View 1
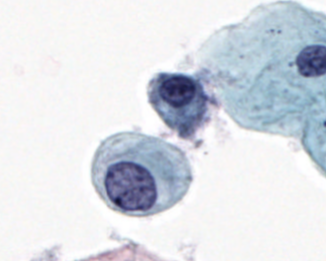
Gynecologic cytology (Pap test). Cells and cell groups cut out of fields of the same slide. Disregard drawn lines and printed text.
Squamous metaplasia.
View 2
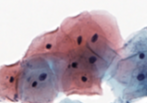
Read as superficial squamous cell(s).
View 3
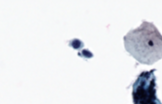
Read as atypical squamous cells, cannot exclude HSIL (ASC-H).
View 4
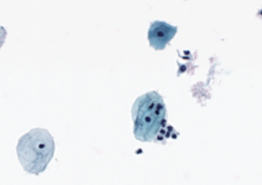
Interpretation: intermediate squamous cell(s).
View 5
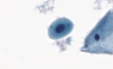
The finding here is parabasal cell(s).
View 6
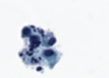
Low-grade squamous intraepithelial lesion (LSIL).